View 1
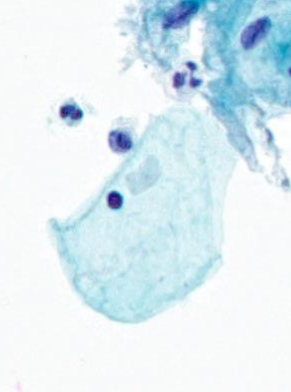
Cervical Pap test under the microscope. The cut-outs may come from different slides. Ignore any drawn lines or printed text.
Read as superficial squamous cell(s).
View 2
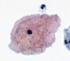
Superficial squamous cell(s).